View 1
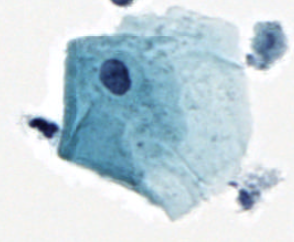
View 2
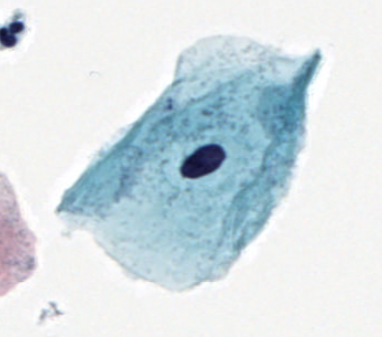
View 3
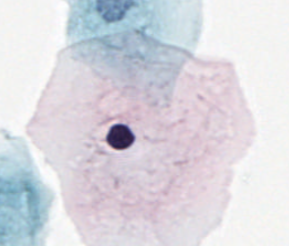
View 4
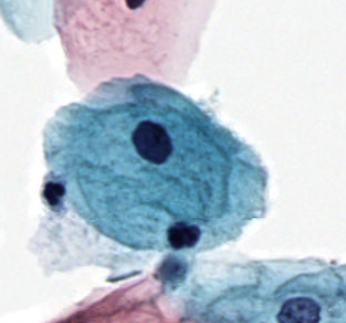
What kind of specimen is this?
Papanicolaou-stained cervical cytology.
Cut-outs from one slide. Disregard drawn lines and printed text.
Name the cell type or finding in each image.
View 1: intermediate squamous cell(s)
View 2: superficial squamous cell(s)
View 3: superficial squamous cell(s)
View 4: intermediate squamous cell(s)